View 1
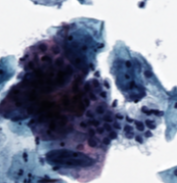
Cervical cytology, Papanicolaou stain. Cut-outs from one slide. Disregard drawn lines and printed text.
Finding: endocervical cell(s)
Category: normal cellular component
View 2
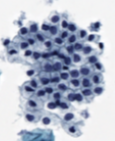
Finding: endocervical cell(s)
Category: normal cellular component
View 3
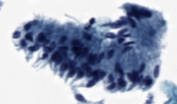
Finding: endocervical cell(s)
Category: normal cellular component
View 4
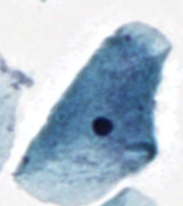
Finding: superficial squamous cell(s)
Category: normal cellular component
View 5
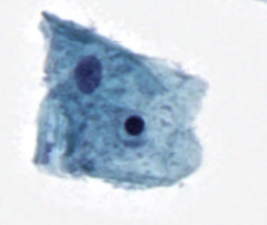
Finding: superficial squamous cell(s)
Category: normal cellular component